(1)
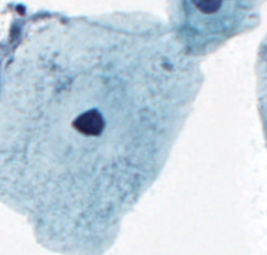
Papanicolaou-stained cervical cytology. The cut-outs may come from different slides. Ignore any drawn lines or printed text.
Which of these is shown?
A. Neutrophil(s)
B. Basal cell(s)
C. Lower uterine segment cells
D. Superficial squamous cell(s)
D. Superficial squamous cell(s)
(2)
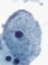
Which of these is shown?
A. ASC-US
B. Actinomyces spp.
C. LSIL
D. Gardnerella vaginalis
D. Gardnerella vaginalis
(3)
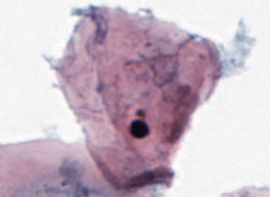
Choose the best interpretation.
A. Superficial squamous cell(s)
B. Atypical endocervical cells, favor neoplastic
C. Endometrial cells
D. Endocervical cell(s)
A. Superficial squamous cell(s)